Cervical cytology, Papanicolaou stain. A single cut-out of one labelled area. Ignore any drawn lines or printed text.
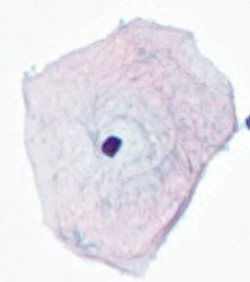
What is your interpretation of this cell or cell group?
Superficial squamous cell(s).